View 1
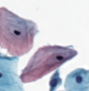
Pap test, light microscopy.
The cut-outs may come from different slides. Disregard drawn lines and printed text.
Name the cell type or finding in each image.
Read as superficial squamous cell(s).
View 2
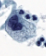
Low-grade squamous intraepithelial lesion (LSIL).
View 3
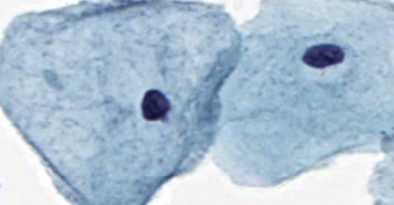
Interpretation: intermediate squamous cell(s).
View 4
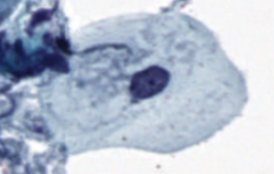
Read as intermediate squamous cell(s).
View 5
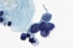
HSIL.